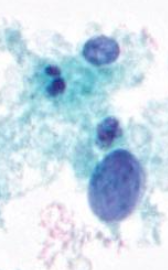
Cervical Pap test under the microscope.
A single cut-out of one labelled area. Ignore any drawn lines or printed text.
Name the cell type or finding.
Seen here: atypical glandular cells, favor neoplastic (AGC-FN) (category: epithelial cell abnormality, glandular).